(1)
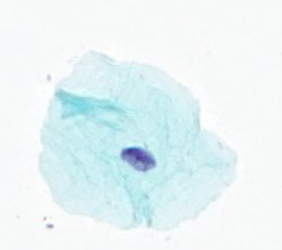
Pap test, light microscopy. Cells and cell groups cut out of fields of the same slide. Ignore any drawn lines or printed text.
{"finding": "intermediate squamous cell(s)", "category": "normal cellular component"}
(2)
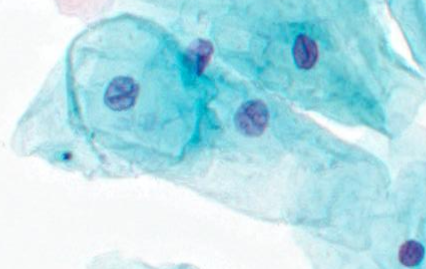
{"finding": "intermediate squamous cell(s)", "category": "normal cellular component"}
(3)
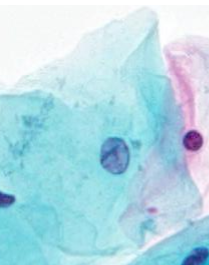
{"finding": "intermediate squamous cell(s)", "category": "normal cellular component"}
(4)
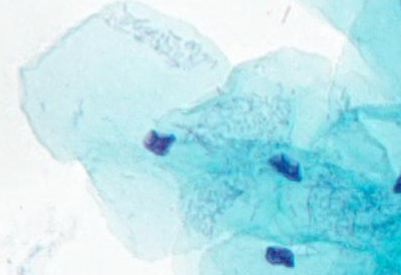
{"finding": "intermediate squamous cell(s)", "category": "normal cellular component"}